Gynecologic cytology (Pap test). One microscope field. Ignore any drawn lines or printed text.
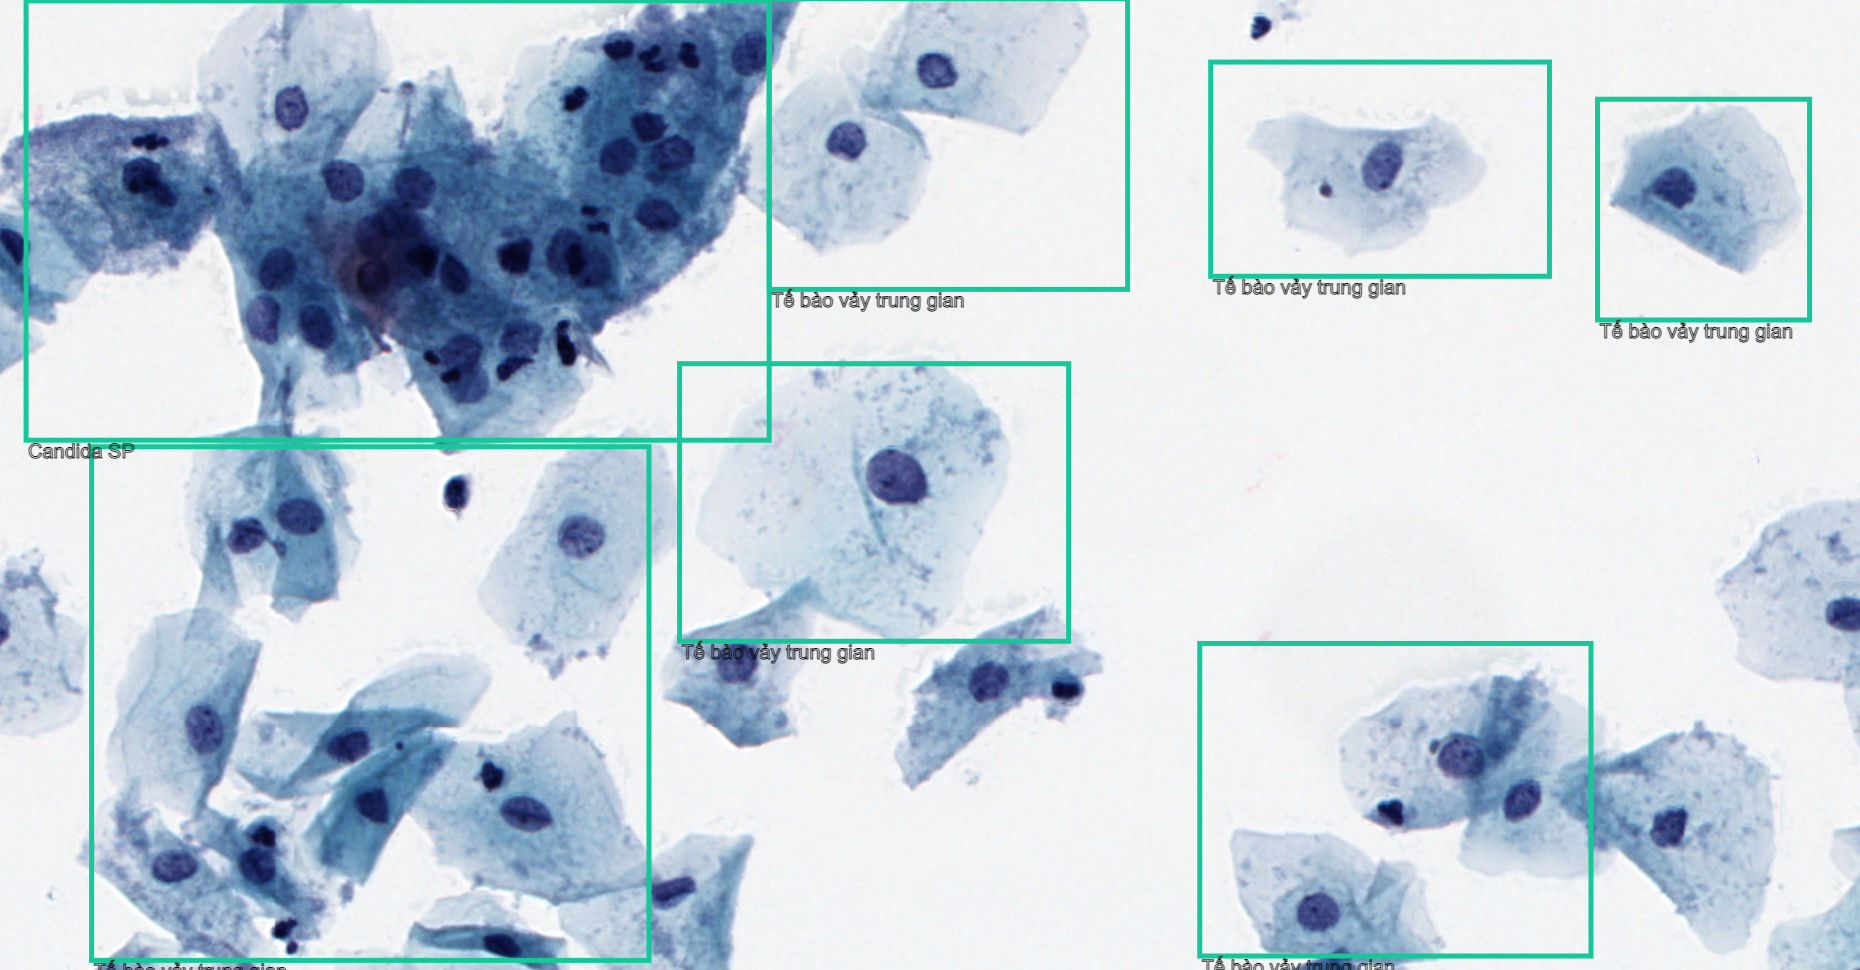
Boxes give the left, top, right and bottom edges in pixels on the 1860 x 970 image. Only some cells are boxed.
- left=26, top=1, right=769, bottom=440: fungal organisms morphologically consistent with Candida spp.
- left=92, top=447, right=649, bottom=960: intermediate squamous cell(s)
- left=680, top=364, right=1069, bottom=641: intermediate squamous cell(s)
- left=769, top=0, right=1128, bottom=289: intermediate squamous cell(s)
- left=1200, top=643, right=1591, bottom=956: intermediate squamous cell(s)
- left=1211, top=62, right=1549, bottom=276: intermediate squamous cell(s)
- left=1265, top=121, right=1488, bottom=265: fungal organisms morphologically consistent with Candida spp.
- left=1329, top=681, right=1589, bottom=842: fungal organisms morphologically consistent with Candida spp.
- left=1598, top=99, right=1810, bottom=320: intermediate squamous cell(s)